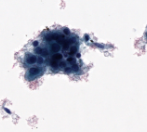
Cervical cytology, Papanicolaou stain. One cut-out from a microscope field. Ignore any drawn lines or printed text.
{"finding": "ASC-H", "category": "epithelial cell abnormality, squamous"}